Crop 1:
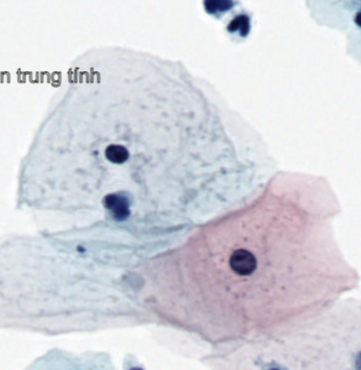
Gynecologic cytology (Pap test).
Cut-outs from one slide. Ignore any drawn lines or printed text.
Superficial squamous cell(s).
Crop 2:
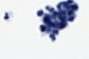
Polymorphonuclear neutrophil(s).
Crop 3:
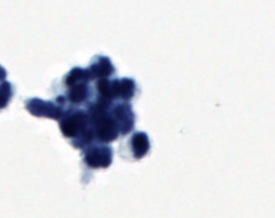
Interpretation: polymorphonuclear neutrophil(s).
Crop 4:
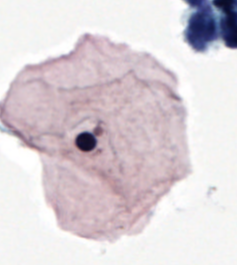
Interpretation: superficial squamous cell(s).